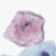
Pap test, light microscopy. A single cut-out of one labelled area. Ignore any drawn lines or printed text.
Seen here: superficial squamous cell(s) (category: normal cellular component).